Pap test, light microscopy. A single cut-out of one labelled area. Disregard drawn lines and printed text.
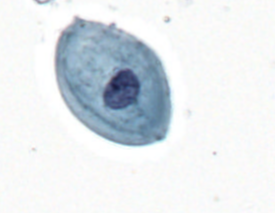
{"finding": "parabasal cell(s)", "category": "normal cellular component"}